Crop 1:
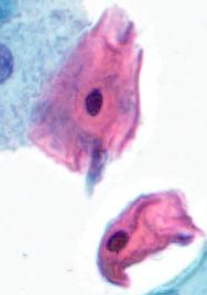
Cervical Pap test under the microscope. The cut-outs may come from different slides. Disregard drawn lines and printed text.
Finding: superficial squamous cell(s)
Category: normal cellular component
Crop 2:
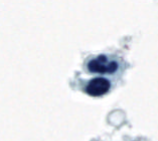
Finding: polymorphonuclear neutrophil(s)
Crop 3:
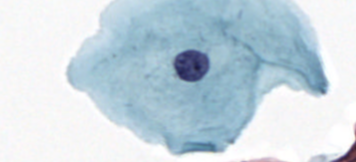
Finding: intermediate squamous cell(s)
Category: normal cellular component
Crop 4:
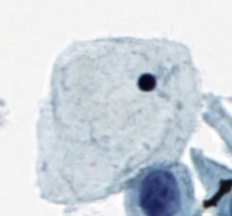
Finding: superficial squamous cell(s)
Category: normal cellular component
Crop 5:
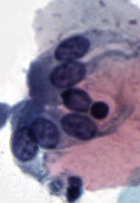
Finding: endocervical glandular cell(s)
Category: normal cellular component